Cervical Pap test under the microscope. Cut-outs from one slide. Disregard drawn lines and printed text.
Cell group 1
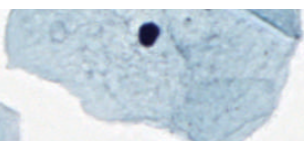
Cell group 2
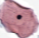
Cell group 1: superficial squamous cell(s)
Cell group 2: superficial squamous cell(s)